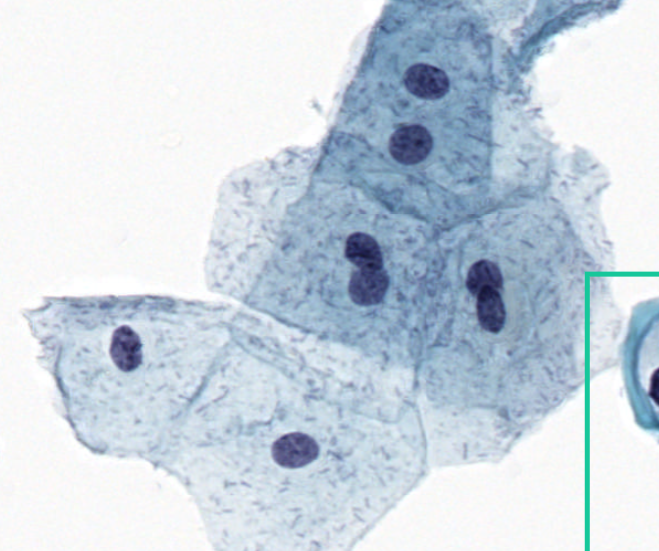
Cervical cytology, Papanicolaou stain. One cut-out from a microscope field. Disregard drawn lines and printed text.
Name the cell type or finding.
The finding here is intermediate squamous cell(s).